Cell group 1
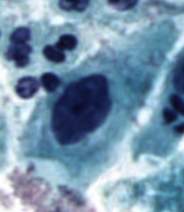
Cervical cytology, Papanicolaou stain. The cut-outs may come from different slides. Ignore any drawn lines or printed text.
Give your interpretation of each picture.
Atypical squamous cells, cannot exclude HSIL (ASC-H).
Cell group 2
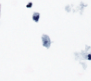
This shows Trichomonas vaginalis.
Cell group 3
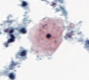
Read as superficial squamous cell(s).
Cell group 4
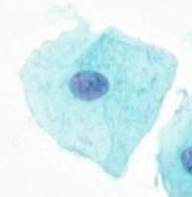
Read as intermediate squamous cell(s).
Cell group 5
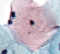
Superficial squamous cell(s).
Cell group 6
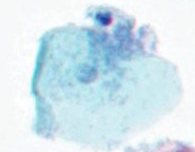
Seen here: superficial squamous cell(s) (category: normal cellular component).